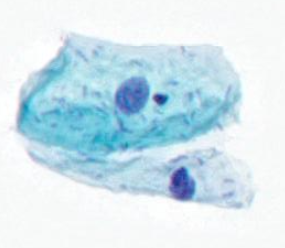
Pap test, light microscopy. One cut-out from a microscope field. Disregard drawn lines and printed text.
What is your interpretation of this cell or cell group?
Read as intermediate squamous cell(s).